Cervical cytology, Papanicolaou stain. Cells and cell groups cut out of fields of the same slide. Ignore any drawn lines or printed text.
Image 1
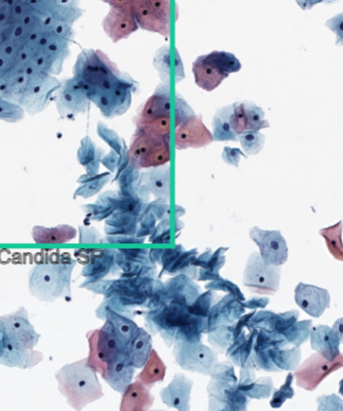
Interpretation: Candida spp.
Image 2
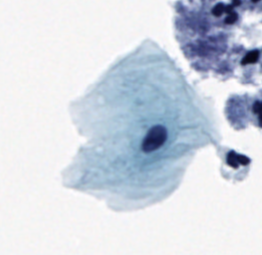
This shows superficial squamous cell(s).
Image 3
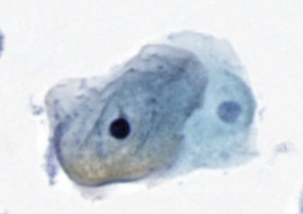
Interpretation: superficial squamous cell(s).
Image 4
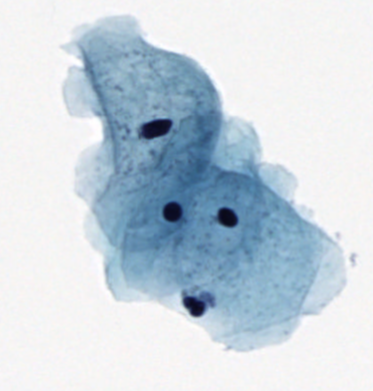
Seen here: superficial squamous cell(s) (category: normal cellular component).